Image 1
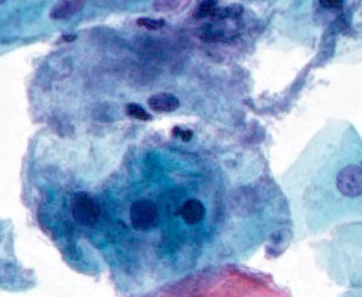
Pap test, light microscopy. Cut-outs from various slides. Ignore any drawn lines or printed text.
Interpretation: Gardnerella vaginalis.
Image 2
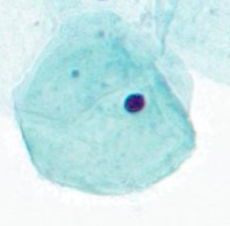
Seen here: superficial squamous cell(s) (category: normal cellular component).
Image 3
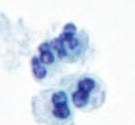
Read as neutrophil(s).
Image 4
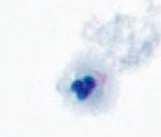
The finding here is neutrophil(s).
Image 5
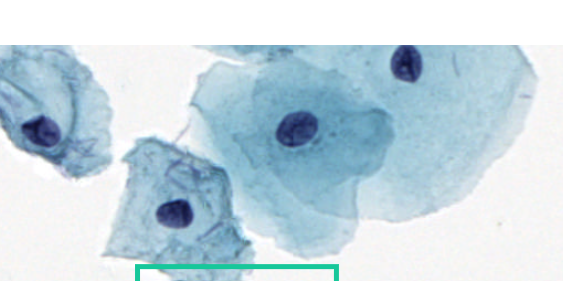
Seen here: intermediate squamous cell(s) (category: normal cellular component).
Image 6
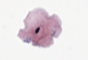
Superficial squamous cell(s).